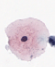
Cervical Pap test under the microscope.
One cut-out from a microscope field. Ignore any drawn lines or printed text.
This shows superficial squamous cell(s).